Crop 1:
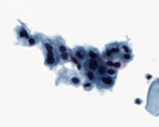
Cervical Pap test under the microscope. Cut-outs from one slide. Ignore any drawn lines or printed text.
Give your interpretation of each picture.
Seen here: HSIL (category: epithelial cell abnormality, squamous).
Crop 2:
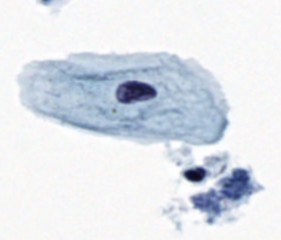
Intermediate squamous cell(s).
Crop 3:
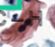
Interpretation: ASC-US.
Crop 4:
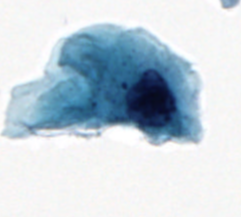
Seen here: low-grade squamous intraepithelial lesion (LSIL) (category: epithelial cell abnormality, squamous).
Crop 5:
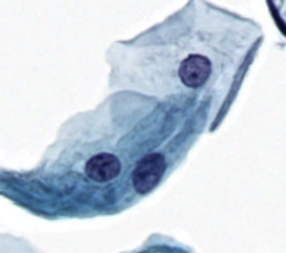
The finding here is intermediate squamous cell(s).
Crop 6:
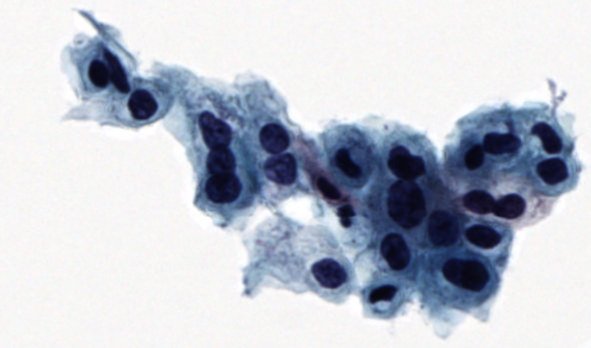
Interpretation: HSIL.
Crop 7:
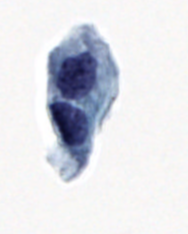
Read as ASC-H.
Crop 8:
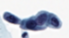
HSIL. Category: epithelial cell abnormality, squamous.